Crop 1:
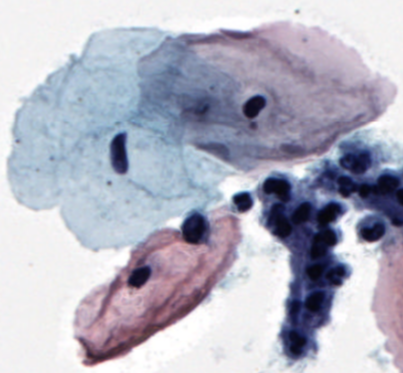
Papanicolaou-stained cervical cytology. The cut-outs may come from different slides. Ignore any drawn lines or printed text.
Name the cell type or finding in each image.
Read as superficial squamous cell(s).
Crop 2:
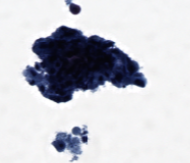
Parabasal cell(s).
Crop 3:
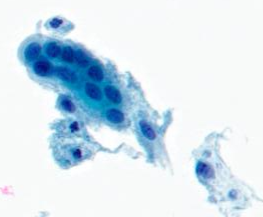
Interpretation: squamous metaplasia.
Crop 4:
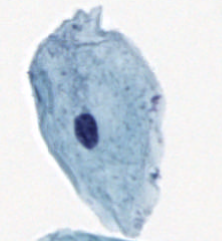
Read as intermediate squamous cell(s).
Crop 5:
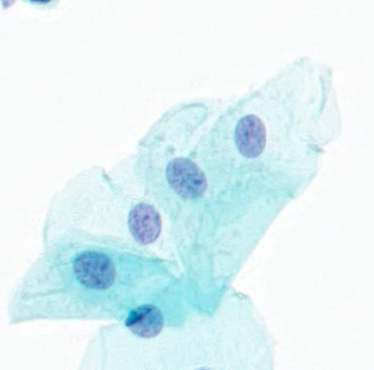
Read as intermediate squamous cell(s).
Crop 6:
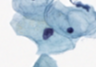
Seen here: atypical squamous cells of undetermined significance (ASC-US) (category: epithelial cell abnormality, squamous).
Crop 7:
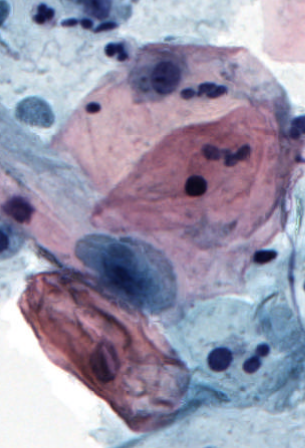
This shows superficial squamous cell(s).
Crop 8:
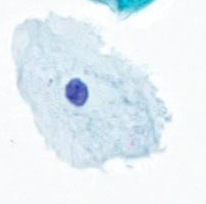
Read as intermediate squamous cell(s).